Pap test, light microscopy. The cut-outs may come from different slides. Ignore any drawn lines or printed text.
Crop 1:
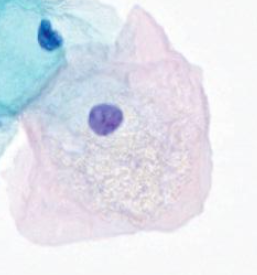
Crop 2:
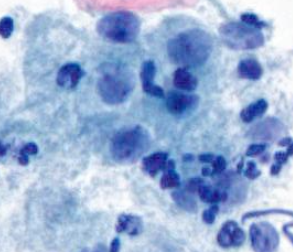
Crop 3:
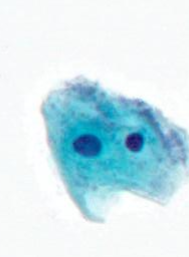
Crop 1: intermediate squamous cell(s)
Crop 2: endocervical glandular cell(s)
Crop 3: intermediate squamous cell(s)